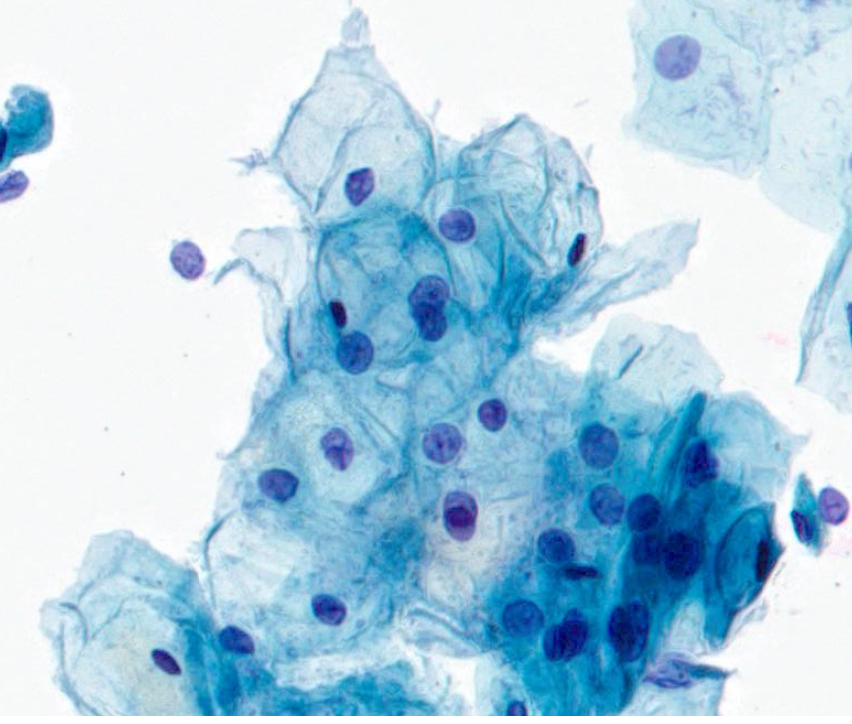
Cervical Pap test under the microscope.
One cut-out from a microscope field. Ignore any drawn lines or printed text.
Intermediate squamous cell(s). Category: normal cellular component.